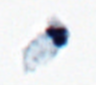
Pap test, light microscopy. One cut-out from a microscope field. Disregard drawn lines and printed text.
Polymorphonuclear neutrophil(s).